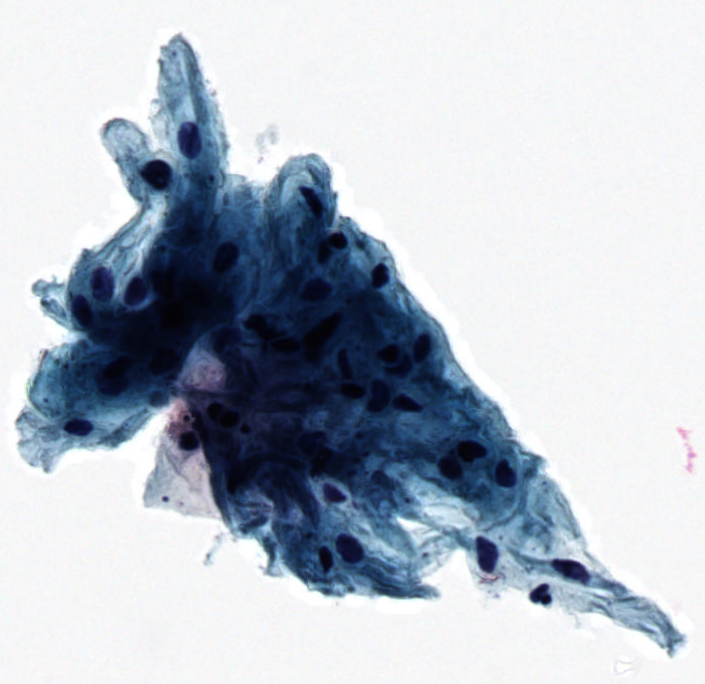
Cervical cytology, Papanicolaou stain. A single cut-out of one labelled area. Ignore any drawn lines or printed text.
The finding here is intermediate squamous cell(s).